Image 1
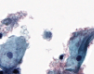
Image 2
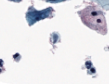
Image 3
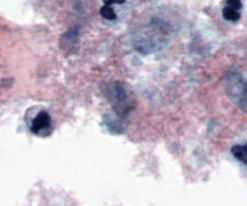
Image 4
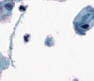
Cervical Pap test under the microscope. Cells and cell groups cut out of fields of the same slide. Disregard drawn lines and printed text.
Image 1: Trichomonas vaginalis
Image 2: Trichomonas vaginalis
Image 3: Trichomonas vaginalis
Image 4: Trichomonas vaginalis